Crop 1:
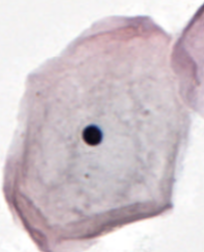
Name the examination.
Pap test, light microscopy.
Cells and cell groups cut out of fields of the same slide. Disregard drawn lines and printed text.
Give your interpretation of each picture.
Read as superficial squamous cell(s).
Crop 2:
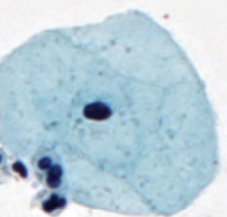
Read as superficial squamous cell(s).
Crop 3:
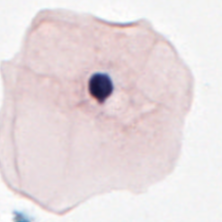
The finding here is superficial squamous cell(s).
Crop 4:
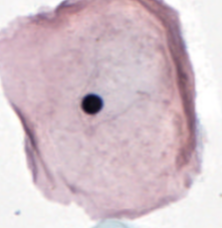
Superficial squamous cell(s).
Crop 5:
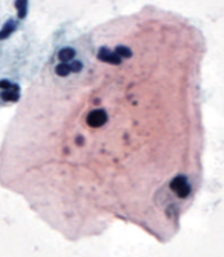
Superficial squamous cell(s).